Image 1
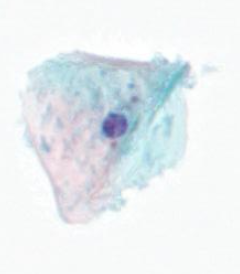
Gynecologic cytology (Pap test).
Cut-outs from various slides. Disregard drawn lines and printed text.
Shift in flora suggestive of bacterial vaginosis.
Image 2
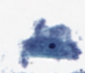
This shows shift in flora suggestive of bacterial vaginosis.
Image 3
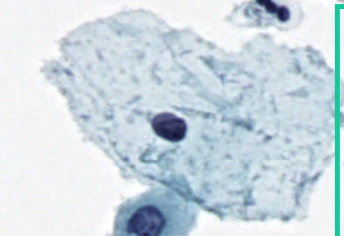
Intermediate squamous cell(s). Category: normal cellular component.